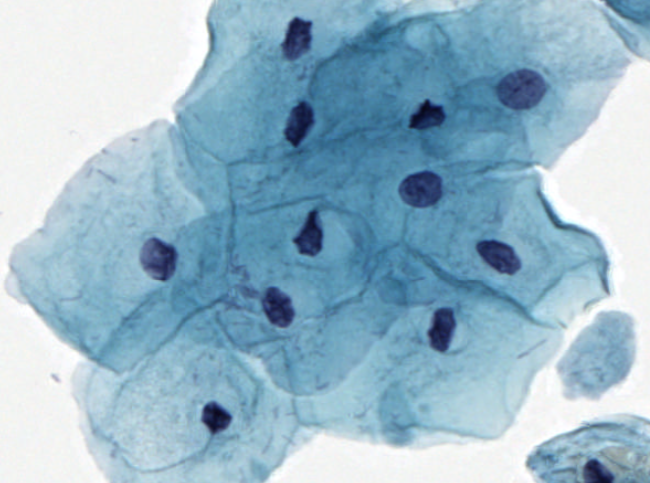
Pap test, light microscopy.
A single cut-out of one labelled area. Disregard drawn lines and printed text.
Finding: intermediate squamous cell(s)
Category: normal cellular component